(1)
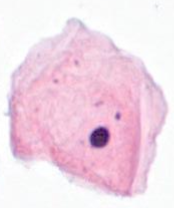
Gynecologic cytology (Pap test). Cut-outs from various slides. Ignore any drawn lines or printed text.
Superficial squamous cell(s). Category: normal cellular component.
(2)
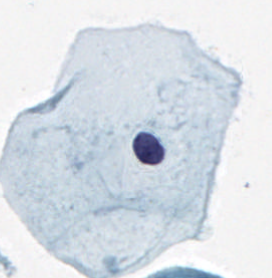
Superficial squamous cell(s).
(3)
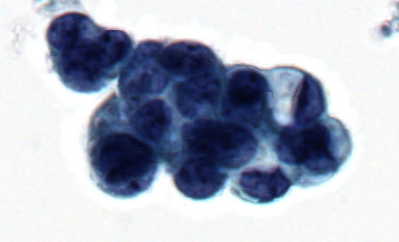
Atypical glandular cells, favor neoplastic. Category: epithelial cell abnormality, glandular.
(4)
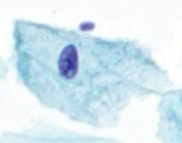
Seen here: intermediate squamous cell(s) (category: normal cellular component).